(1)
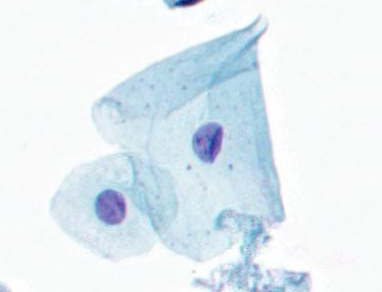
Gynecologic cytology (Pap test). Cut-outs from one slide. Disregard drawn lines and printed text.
{"finding": "intermediate squamous cell(s)", "category": "normal cellular component"}
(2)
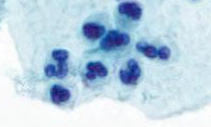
{"finding": "neutrophil(s)"}
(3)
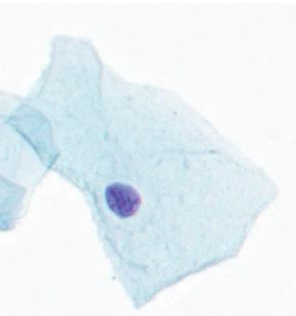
{"finding": "intermediate squamous cell(s)", "category": "normal cellular component"}
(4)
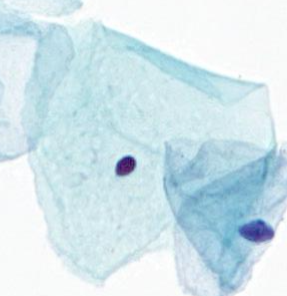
{"finding": "superficial squamous cell(s)", "category": "normal cellular component"}
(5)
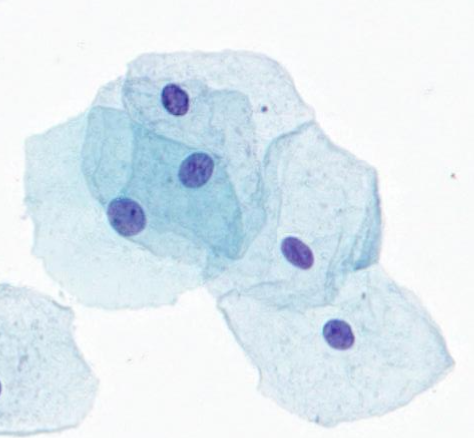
{"finding": "intermediate squamous cell(s)", "category": "normal cellular component"}
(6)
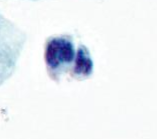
{"finding": "neutrophil(s)"}